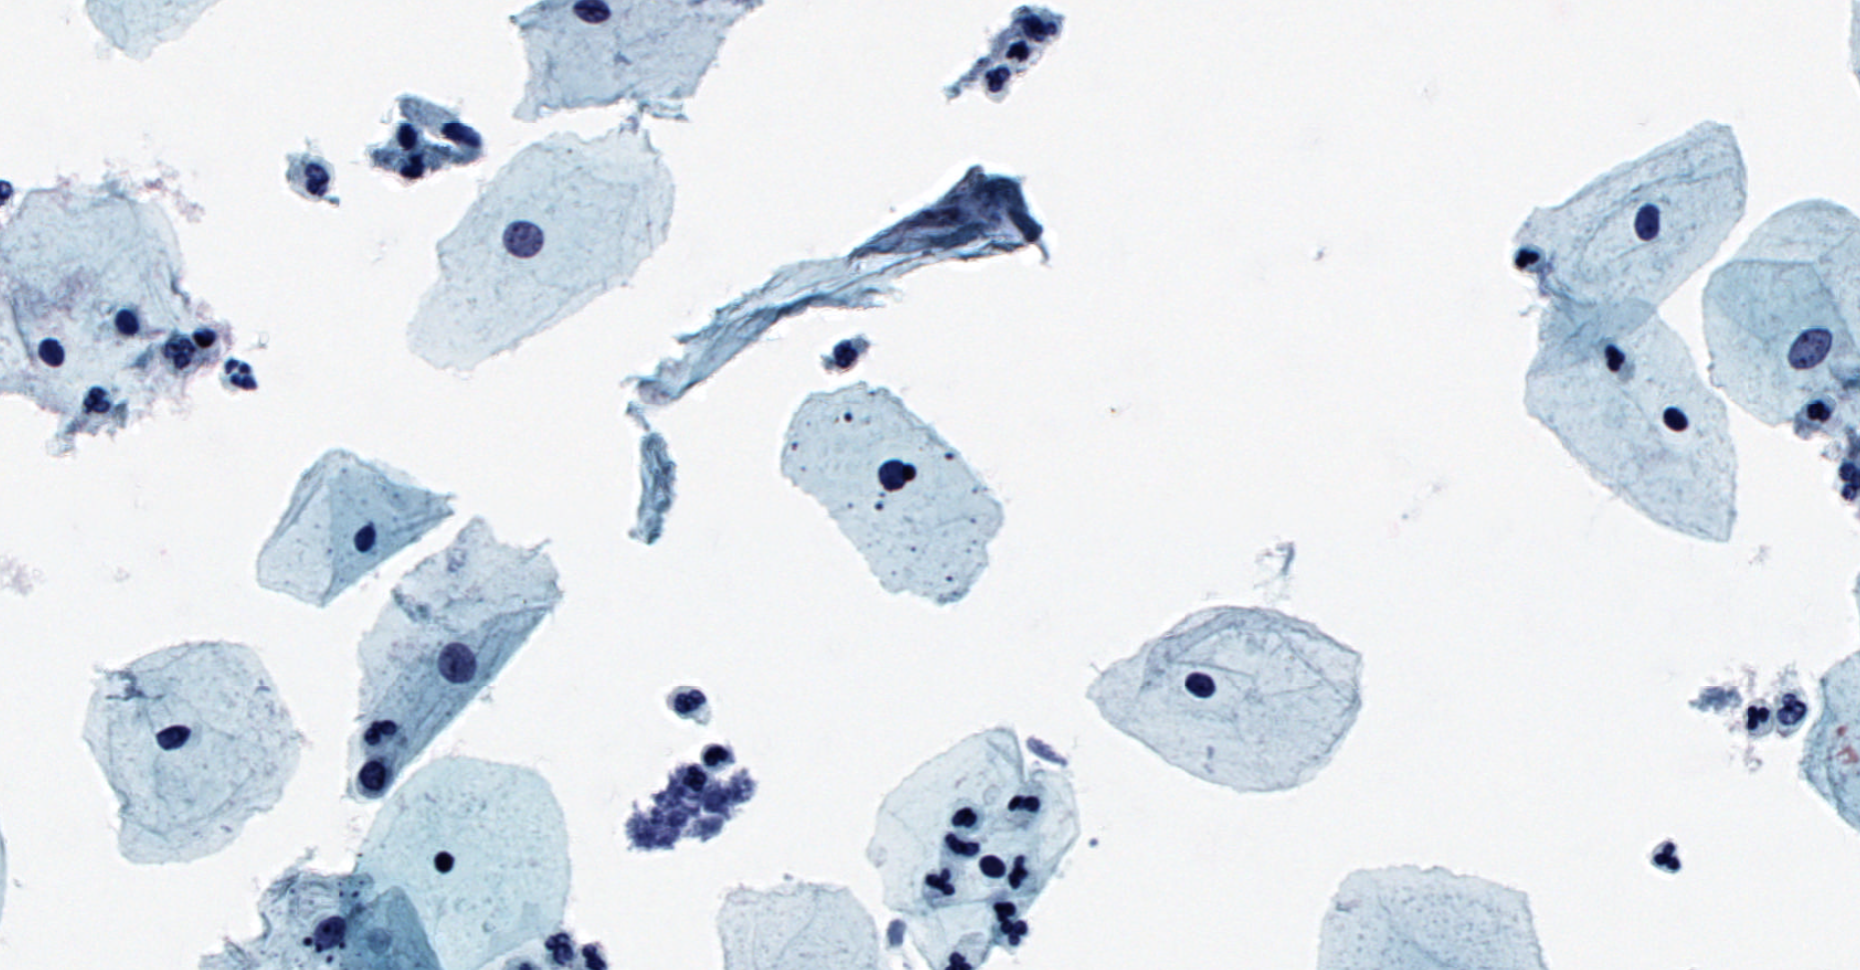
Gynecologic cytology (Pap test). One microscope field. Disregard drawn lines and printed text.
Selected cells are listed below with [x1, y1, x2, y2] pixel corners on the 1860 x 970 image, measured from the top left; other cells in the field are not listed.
1. Intermediate squamous cell(s): [52, 471, 583, 921]
2. Intermediate squamous cell(s): [380, 16, 837, 383]
3. Polymorphonuclear neutrophil(s): [631, 661, 828, 899]
4. Superficial squamous cell(s): [1097, 580, 1425, 842]
5. Intermediate squamous cell(s): [1499, 71, 1860, 563]